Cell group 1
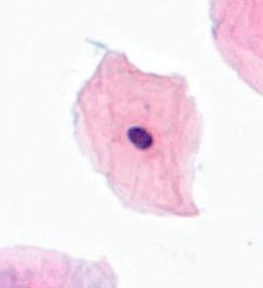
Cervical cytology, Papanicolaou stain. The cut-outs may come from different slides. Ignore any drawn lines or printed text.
This shows superficial squamous cell(s).
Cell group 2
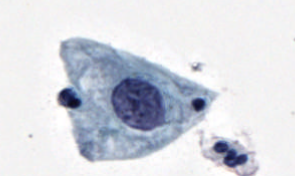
Read as ASC-US.
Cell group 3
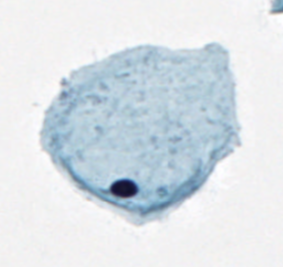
Superficial squamous cell(s). Category: normal cellular component.
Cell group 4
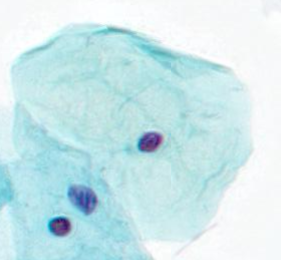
Superficial squamous cell(s).